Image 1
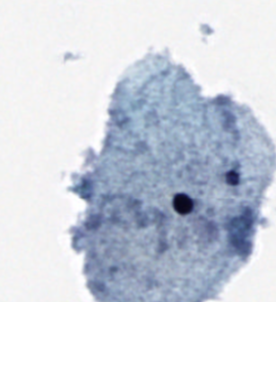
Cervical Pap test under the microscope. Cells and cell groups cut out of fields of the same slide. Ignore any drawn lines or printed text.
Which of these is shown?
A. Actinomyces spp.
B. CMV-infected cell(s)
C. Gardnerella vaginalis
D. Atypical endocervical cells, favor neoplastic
C. Gardnerella vaginalis
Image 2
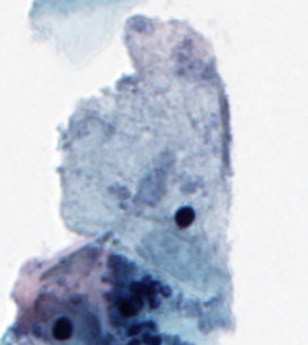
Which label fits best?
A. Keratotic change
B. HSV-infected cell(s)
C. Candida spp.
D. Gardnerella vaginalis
D. Gardnerella vaginalis
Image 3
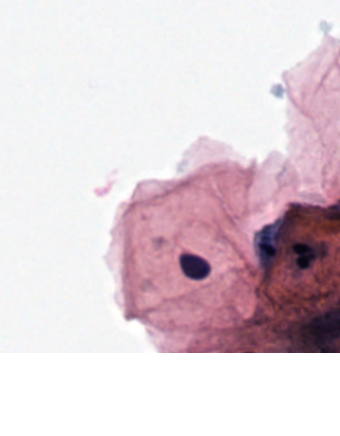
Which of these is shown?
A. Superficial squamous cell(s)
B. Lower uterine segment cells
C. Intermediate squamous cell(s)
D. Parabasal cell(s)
A. Superficial squamous cell(s)